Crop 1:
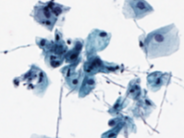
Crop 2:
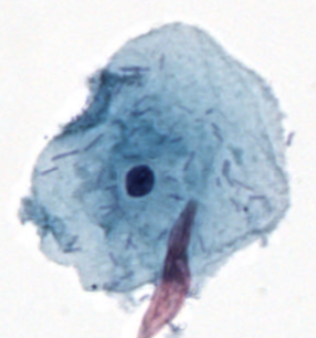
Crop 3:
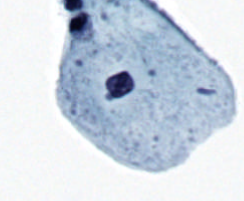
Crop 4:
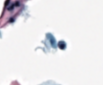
Pap test, light microscopy.
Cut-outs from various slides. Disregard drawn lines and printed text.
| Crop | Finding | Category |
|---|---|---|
| 1 | fungal organisms morphologically consistent with Candida spp. | organism |
| 2 | superficial squamous cell(s) | normal cellular component |
| 3 | superficial squamous cell(s) | normal cellular component |
| 4 | Trichomonas vaginalis | organism |